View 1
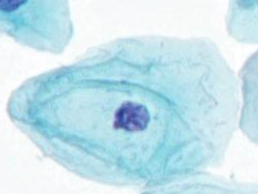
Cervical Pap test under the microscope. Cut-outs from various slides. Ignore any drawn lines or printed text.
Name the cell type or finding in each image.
The finding here is ASC-US.
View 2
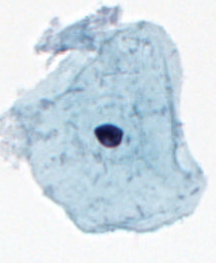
This shows superficial squamous cell(s).